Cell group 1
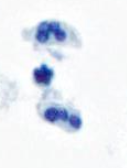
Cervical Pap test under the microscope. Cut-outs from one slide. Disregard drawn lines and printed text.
The finding here is polymorphonuclear neutrophil(s).
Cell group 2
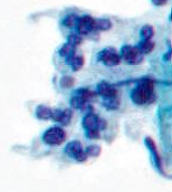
Polymorphonuclear neutrophil(s).